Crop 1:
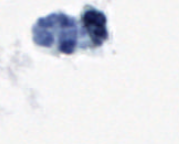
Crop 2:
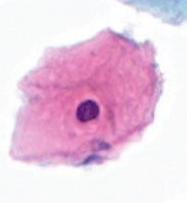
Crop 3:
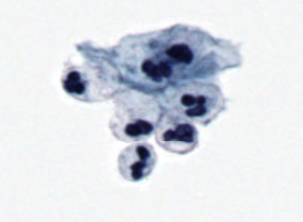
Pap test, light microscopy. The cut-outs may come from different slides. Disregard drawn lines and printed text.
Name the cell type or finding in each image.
Crop 1: neutrophil(s)
Crop 2: superficial squamous cell(s)
Crop 3: neutrophil(s)